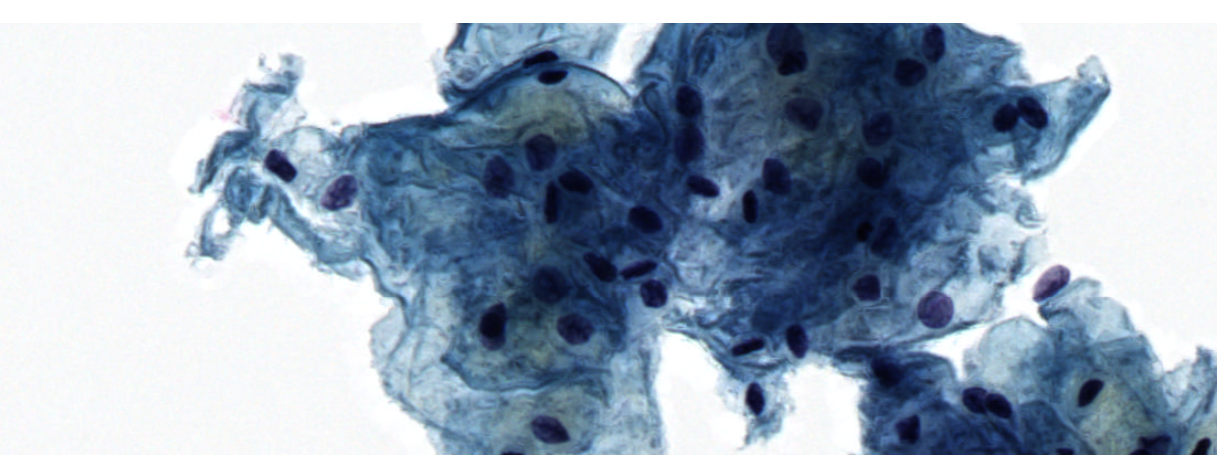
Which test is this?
Cervical Pap test under the microscope.
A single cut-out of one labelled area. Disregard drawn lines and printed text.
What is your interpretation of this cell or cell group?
This shows intermediate squamous cell(s).